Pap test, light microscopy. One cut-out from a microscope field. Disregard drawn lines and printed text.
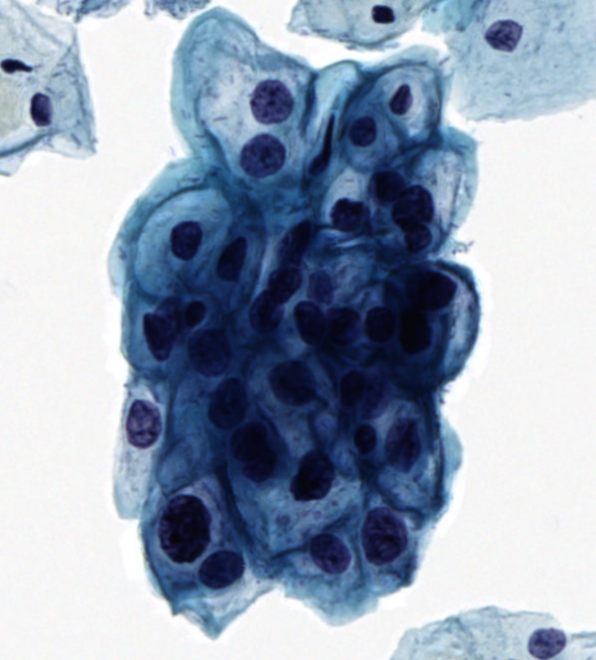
Finding: LSIL
Category: epithelial cell abnormality, squamous